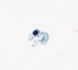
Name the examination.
Papanicolaou-stained cervical cytology.
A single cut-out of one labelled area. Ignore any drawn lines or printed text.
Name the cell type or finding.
Neutrophil(s).